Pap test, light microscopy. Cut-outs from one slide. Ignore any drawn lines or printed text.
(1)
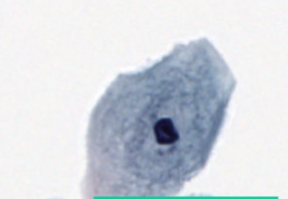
Finding: intermediate squamous cell(s)
Category: normal cellular component
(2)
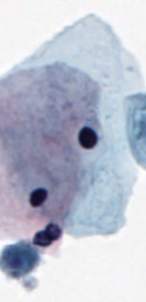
Finding: superficial squamous cell(s)
Category: normal cellular component
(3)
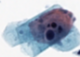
Finding: squamous cell(s) with repair
Category: non-neoplastic finding